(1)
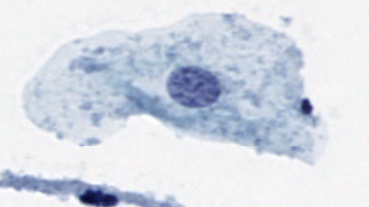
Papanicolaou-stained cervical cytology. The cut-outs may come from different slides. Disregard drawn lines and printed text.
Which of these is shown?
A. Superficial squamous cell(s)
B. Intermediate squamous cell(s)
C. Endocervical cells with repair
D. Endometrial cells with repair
B. Intermediate squamous cell(s)
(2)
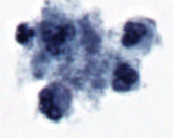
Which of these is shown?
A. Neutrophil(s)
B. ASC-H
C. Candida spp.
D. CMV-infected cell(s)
A. Neutrophil(s)
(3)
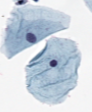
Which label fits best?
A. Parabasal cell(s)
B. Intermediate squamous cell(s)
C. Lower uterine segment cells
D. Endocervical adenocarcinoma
B. Intermediate squamous cell(s)